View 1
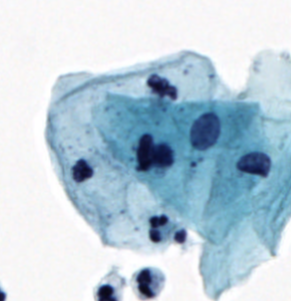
Gynecologic cytology (Pap test).
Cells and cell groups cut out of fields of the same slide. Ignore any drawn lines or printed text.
Read as intermediate squamous cell(s).
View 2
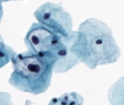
Seen here: low-grade squamous intraepithelial lesion (LSIL) (category: epithelial cell abnormality, squamous).
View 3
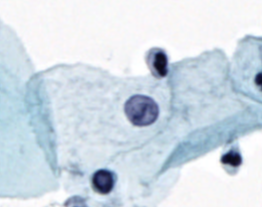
Intermediate squamous cell(s).
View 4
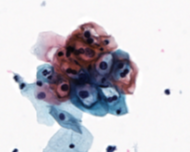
This shows low-grade squamous intraepithelial lesion (LSIL).
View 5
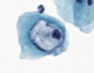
Low-grade squamous intraepithelial lesion (LSIL). Category: epithelial cell abnormality, squamous.
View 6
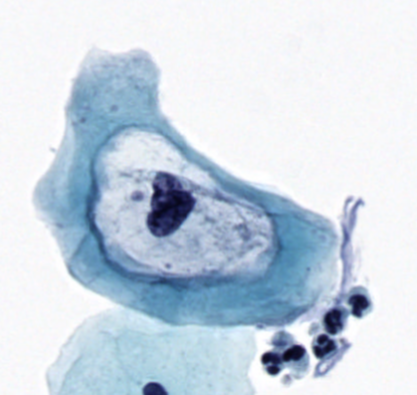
Interpretation: low-grade squamous intraepithelial lesion (LSIL).
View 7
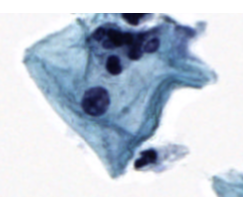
Seen here: intermediate squamous cell(s) (category: normal cellular component).
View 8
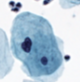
Interpretation: atypical squamous cells of undetermined significance (ASC-US).